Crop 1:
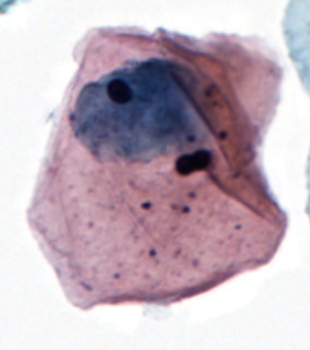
Cervical cytology, Papanicolaou stain.
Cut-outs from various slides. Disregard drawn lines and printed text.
Interpretation: superficial squamous cell(s).
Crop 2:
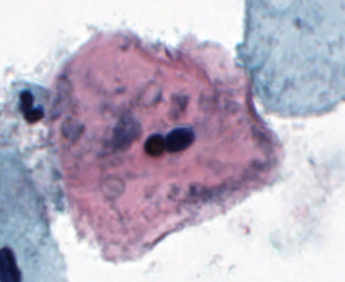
This shows superficial squamous cell(s).
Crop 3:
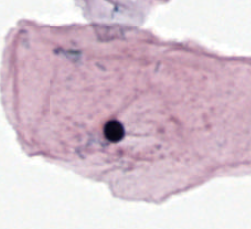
Read as superficial squamous cell(s).
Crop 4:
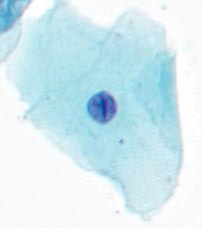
The finding here is intermediate squamous cell(s).